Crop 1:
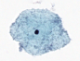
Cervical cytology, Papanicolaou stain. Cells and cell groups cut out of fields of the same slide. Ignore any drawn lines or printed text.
Finding: superficial squamous cell(s)
Category: normal cellular component
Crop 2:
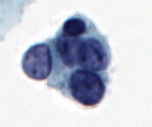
Finding: high-grade squamous intraepithelial lesion (HSIL)
Category: epithelial cell abnormality, squamous
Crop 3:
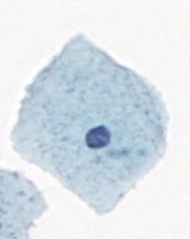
Finding: intermediate squamous cell(s)
Category: normal cellular component
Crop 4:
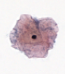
Finding: superficial squamous cell(s)
Category: normal cellular component